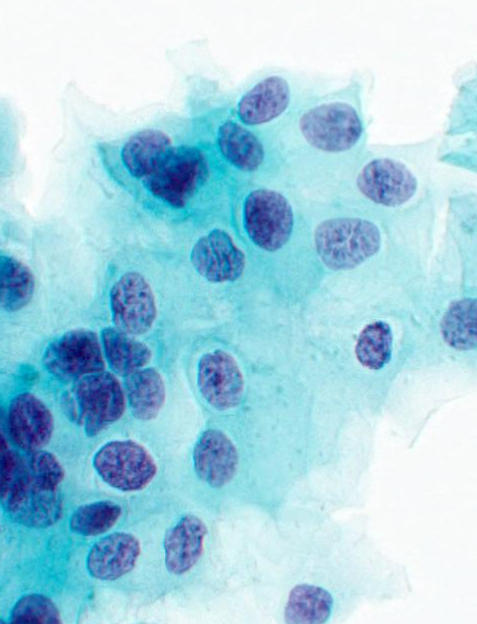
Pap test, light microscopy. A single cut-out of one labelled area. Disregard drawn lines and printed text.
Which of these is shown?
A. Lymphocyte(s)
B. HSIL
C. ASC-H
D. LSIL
D. LSIL